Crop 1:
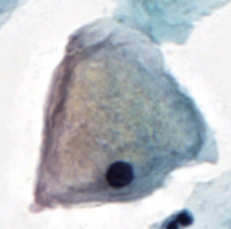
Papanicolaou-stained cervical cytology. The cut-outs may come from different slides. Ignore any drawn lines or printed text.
{"finding": "superficial squamous cell(s)", "category": "normal cellular component"}
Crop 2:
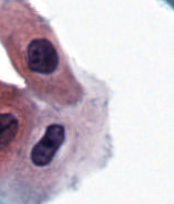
{"finding": "keratotic change", "category": "non-neoplastic finding"}
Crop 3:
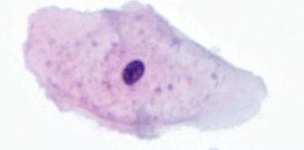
{"finding": "superficial squamous cell(s)", "category": "normal cellular component"}
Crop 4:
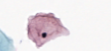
{"finding": "superficial squamous cell(s)", "category": "normal cellular component"}
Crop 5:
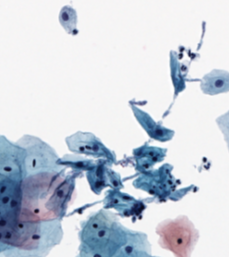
{"finding": "Candida spp.", "category": "organism"}